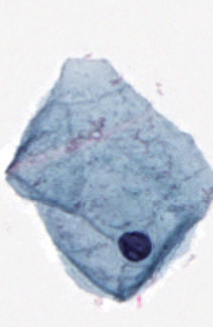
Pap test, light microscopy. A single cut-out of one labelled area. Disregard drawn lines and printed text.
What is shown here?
Interpretation: intermediate squamous cell(s).